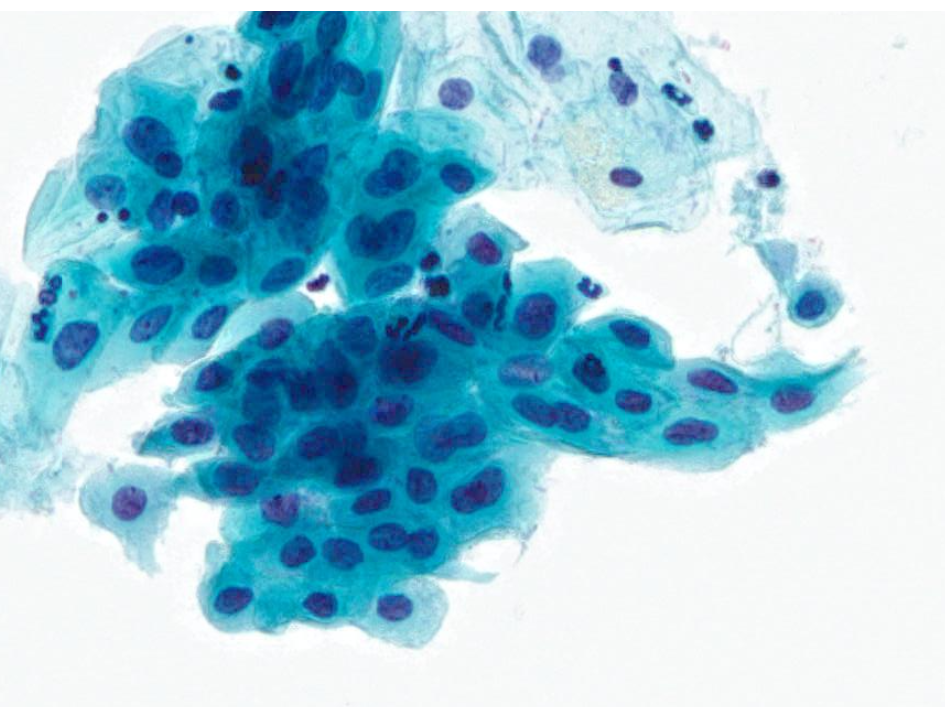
Pap test, light microscopy.
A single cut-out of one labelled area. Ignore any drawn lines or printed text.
This shows squamous metaplasia.